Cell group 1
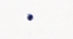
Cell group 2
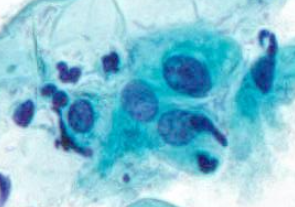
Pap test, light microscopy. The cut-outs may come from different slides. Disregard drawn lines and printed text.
Cell group 1: neutrophil(s)
Cell group 2: squamous metaplasia